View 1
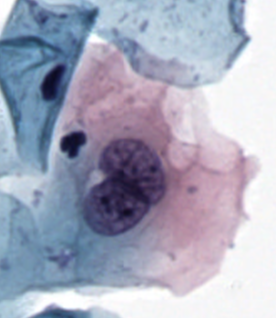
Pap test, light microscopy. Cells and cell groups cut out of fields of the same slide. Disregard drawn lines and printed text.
Finding: LSIL
Category: epithelial cell abnormality, squamous
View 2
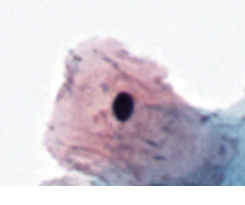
Finding: superficial squamous cell(s)
Category: normal cellular component
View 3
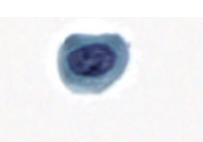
Finding: squamous metaplasia
Category: non-neoplastic finding
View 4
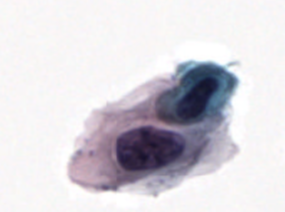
Finding: LSIL
Category: epithelial cell abnormality, squamous
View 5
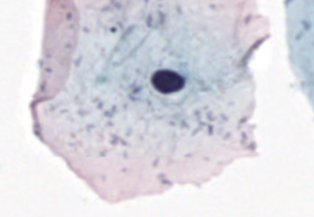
Finding: superficial squamous cell(s)
Category: normal cellular component